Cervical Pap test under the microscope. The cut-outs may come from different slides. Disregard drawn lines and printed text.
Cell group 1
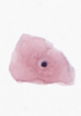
Seen here: superficial squamous cell(s) (category: normal cellular component).
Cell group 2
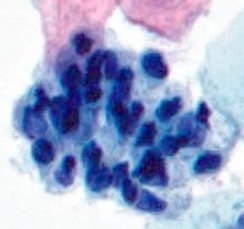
The finding here is endocervical cell(s).
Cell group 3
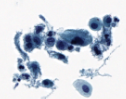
Interpretation: parabasal cell(s).
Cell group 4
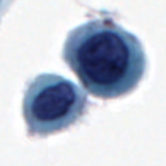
Atypical squamous cells, cannot exclude HSIL (ASC-H). Category: epithelial cell abnormality, squamous.
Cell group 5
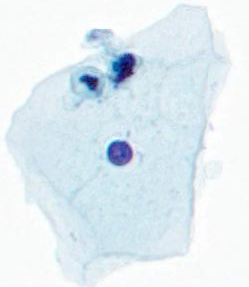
Read as superficial squamous cell(s).
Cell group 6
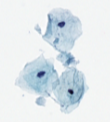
Read as superficial squamous cell(s).